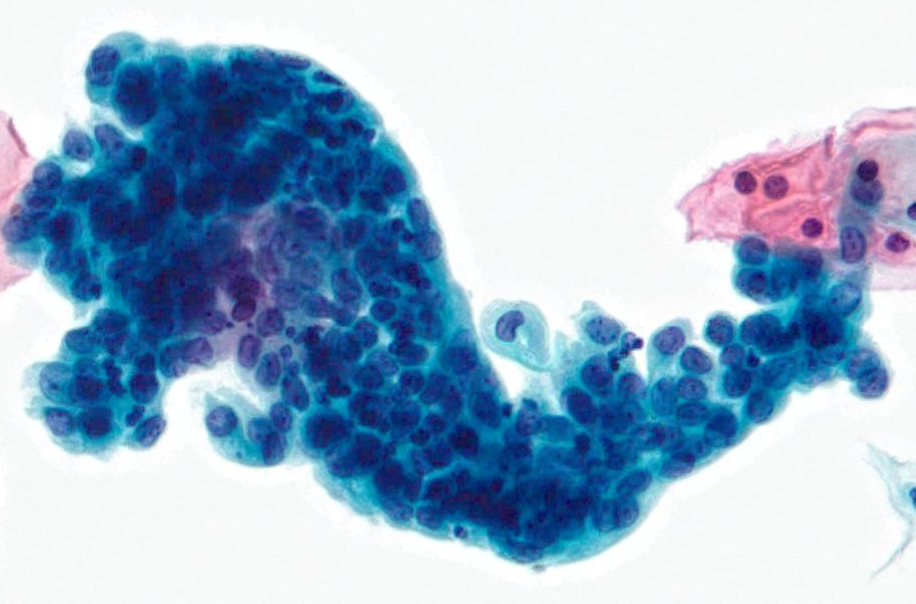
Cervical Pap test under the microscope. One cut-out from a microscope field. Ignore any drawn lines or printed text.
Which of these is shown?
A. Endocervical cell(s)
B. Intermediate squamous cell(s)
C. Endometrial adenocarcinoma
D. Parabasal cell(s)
A. Endocervical cell(s)